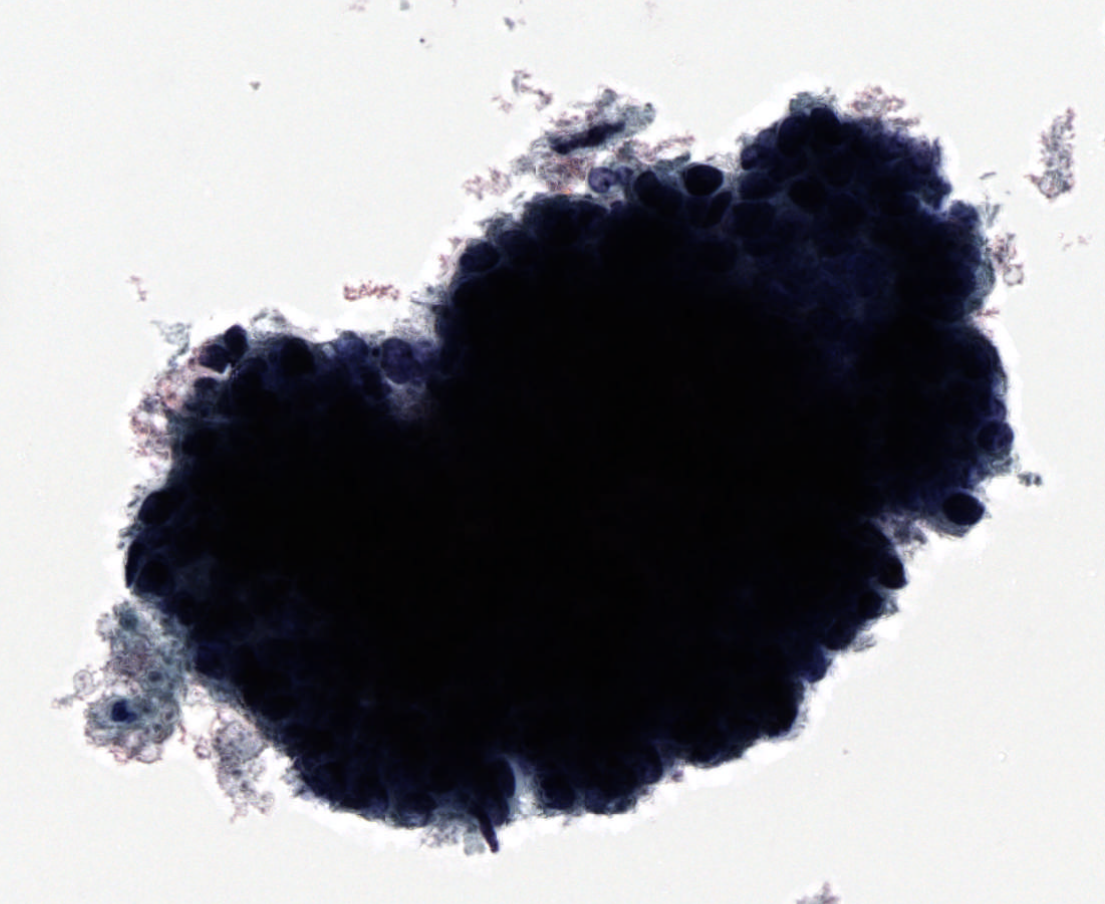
Papanicolaou-stained cervical cytology.
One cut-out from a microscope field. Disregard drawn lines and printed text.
{"finding": "HSIL", "category": "epithelial cell abnormality, squamous"}